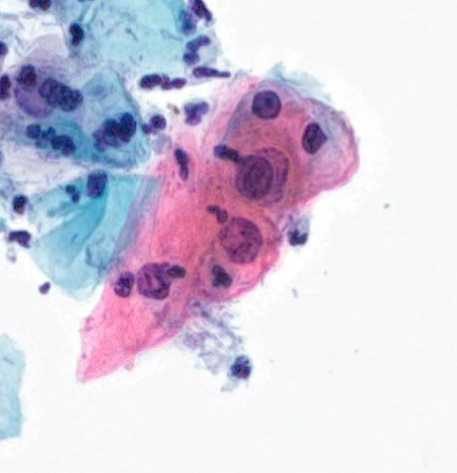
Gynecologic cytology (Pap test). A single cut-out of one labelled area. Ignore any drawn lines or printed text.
This shows atypical squamous cells of undetermined significance (ASC-US).